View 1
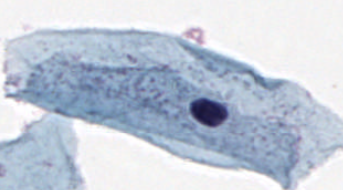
Cervical cytology, Papanicolaou stain.
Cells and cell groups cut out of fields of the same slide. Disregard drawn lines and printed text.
Finding: intermediate squamous cell(s)
Category: normal cellular component
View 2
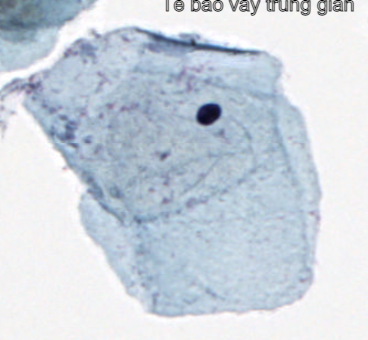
Finding: superficial squamous cell(s)
Category: normal cellular component
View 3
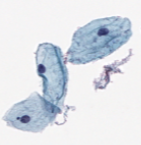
Finding: intermediate squamous cell(s)
Category: normal cellular component
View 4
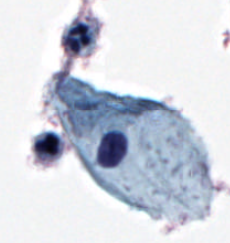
Finding: intermediate squamous cell(s)
Category: normal cellular component
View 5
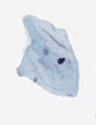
Finding: intermediate squamous cell(s)
Category: normal cellular component
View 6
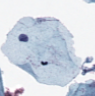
Finding: intermediate squamous cell(s)
Category: normal cellular component